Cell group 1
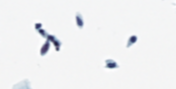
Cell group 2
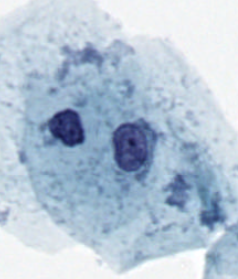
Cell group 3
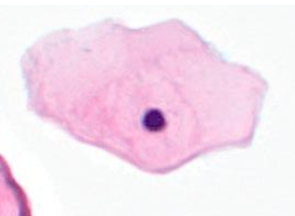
Papanicolaou-stained cervical cytology.
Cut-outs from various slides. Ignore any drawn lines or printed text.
Cell group 1: endocervical glandular cell(s)
Cell group 2: intermediate squamous cell(s)
Cell group 3: superficial squamous cell(s)